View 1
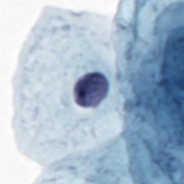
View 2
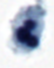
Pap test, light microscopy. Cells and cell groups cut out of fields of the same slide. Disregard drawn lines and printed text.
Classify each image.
View 1: intermediate squamous cell(s)
View 2: neutrophil(s)